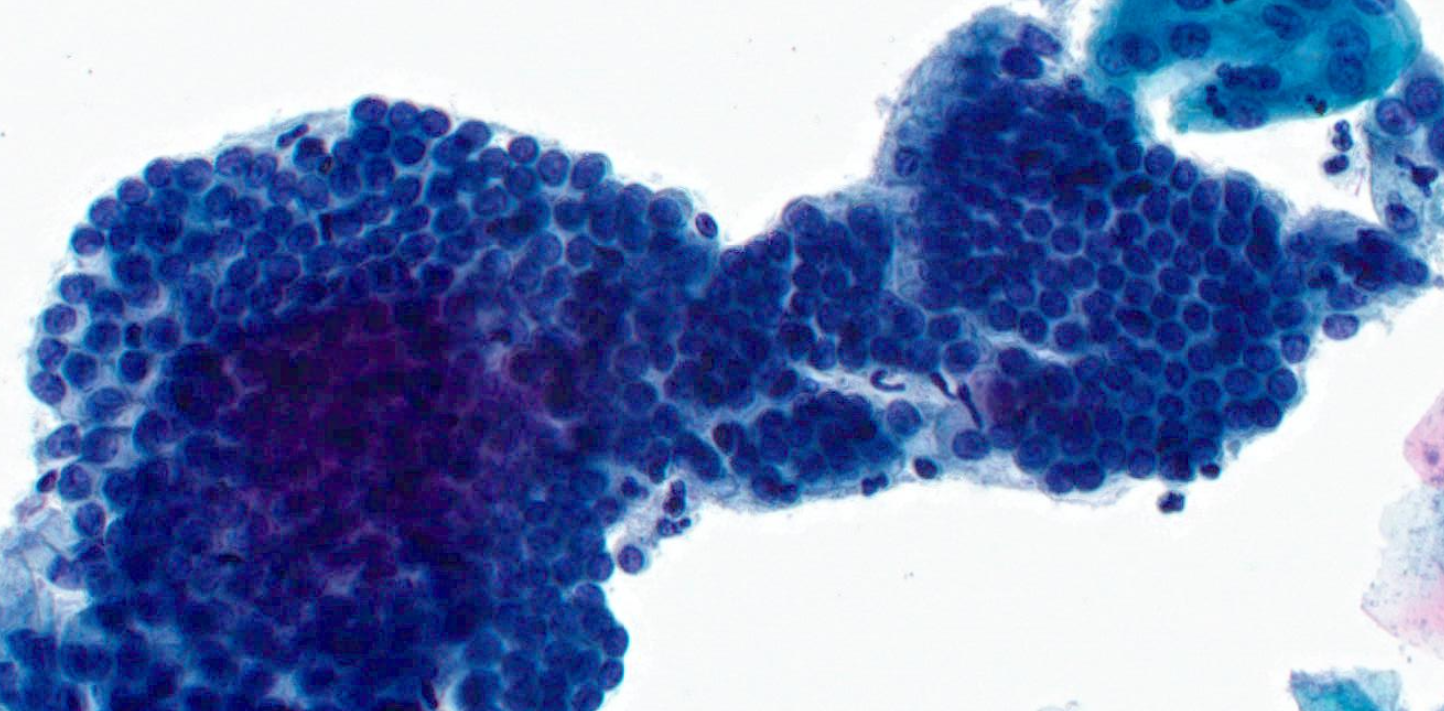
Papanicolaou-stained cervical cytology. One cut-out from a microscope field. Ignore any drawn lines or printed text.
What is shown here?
Endocervical cell(s). Category: normal cellular component.